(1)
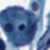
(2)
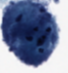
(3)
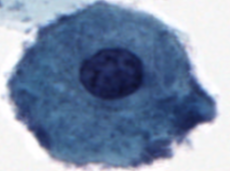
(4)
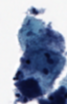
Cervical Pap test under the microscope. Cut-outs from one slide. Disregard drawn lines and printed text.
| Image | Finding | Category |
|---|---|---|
| 1 | Gardnerella vaginalis | organism |
| 2 | Gardnerella vaginalis | organism |
| 3 | Gardnerella vaginalis | organism |
| 4 | Gardnerella vaginalis | organism |